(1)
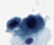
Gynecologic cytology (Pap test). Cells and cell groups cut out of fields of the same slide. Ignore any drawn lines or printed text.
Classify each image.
Read as parabasal cell(s).
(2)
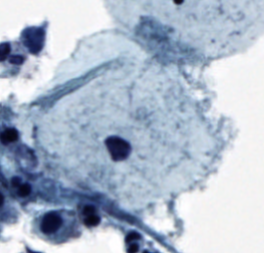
The finding here is superficial squamous cell(s).
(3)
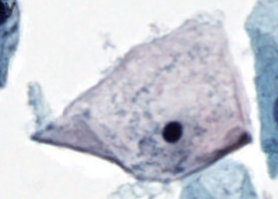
Superficial squamous cell(s). Category: normal cellular component.
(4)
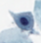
Squamous metaplasia. Category: non-neoplastic finding.
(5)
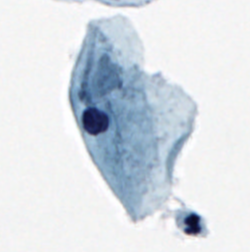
Read as superficial squamous cell(s).